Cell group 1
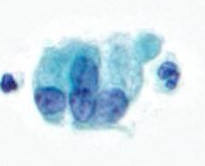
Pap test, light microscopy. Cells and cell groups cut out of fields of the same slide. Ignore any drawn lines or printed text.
Finding: endocervical cell(s)
Category: normal cellular component
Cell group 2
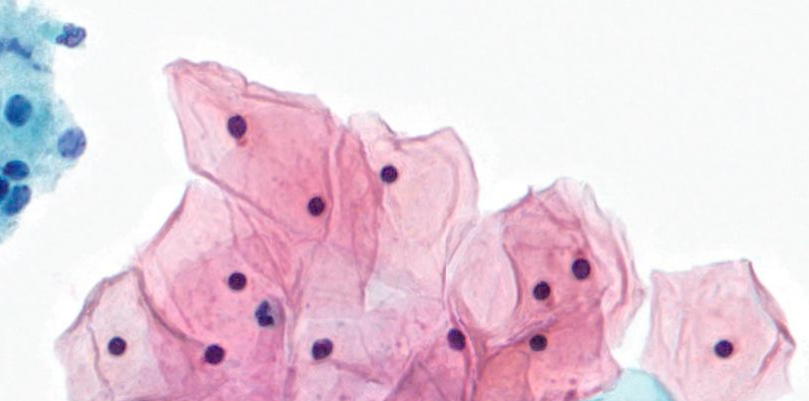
Finding: superficial squamous cell(s)
Category: normal cellular component
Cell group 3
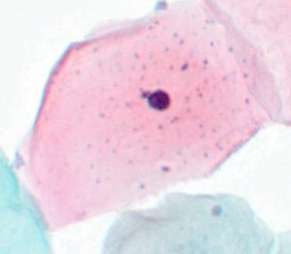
Finding: superficial squamous cell(s)
Category: normal cellular component
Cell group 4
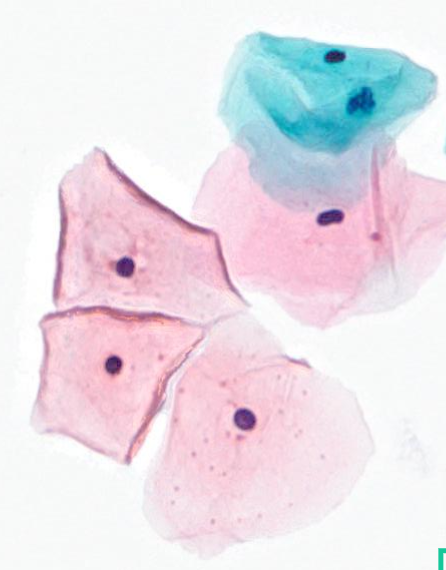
Finding: superficial squamous cell(s)
Category: normal cellular component
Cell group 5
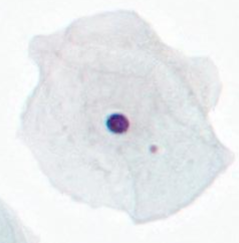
Finding: superficial squamous cell(s)
Category: normal cellular component
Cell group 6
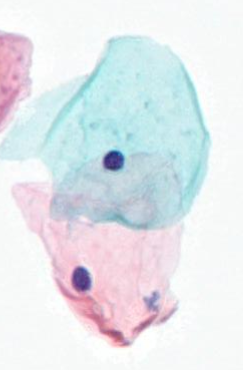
Finding: superficial squamous cell(s)
Category: normal cellular component